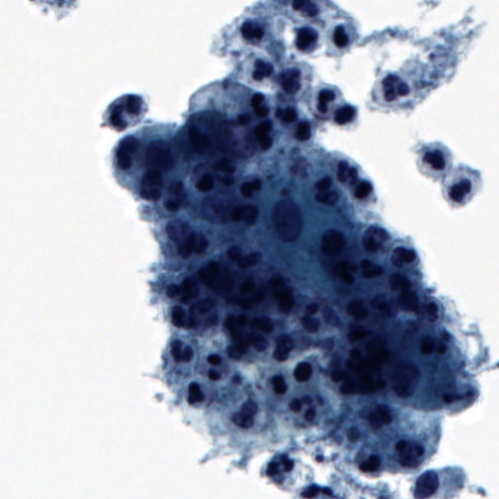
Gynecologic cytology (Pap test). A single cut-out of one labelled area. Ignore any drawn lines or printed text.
Interpretation: squamous metaplasia.